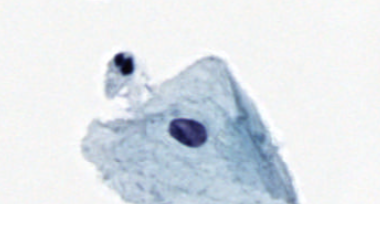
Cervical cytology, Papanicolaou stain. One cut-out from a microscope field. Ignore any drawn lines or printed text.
The finding here is intermediate squamous cell(s).